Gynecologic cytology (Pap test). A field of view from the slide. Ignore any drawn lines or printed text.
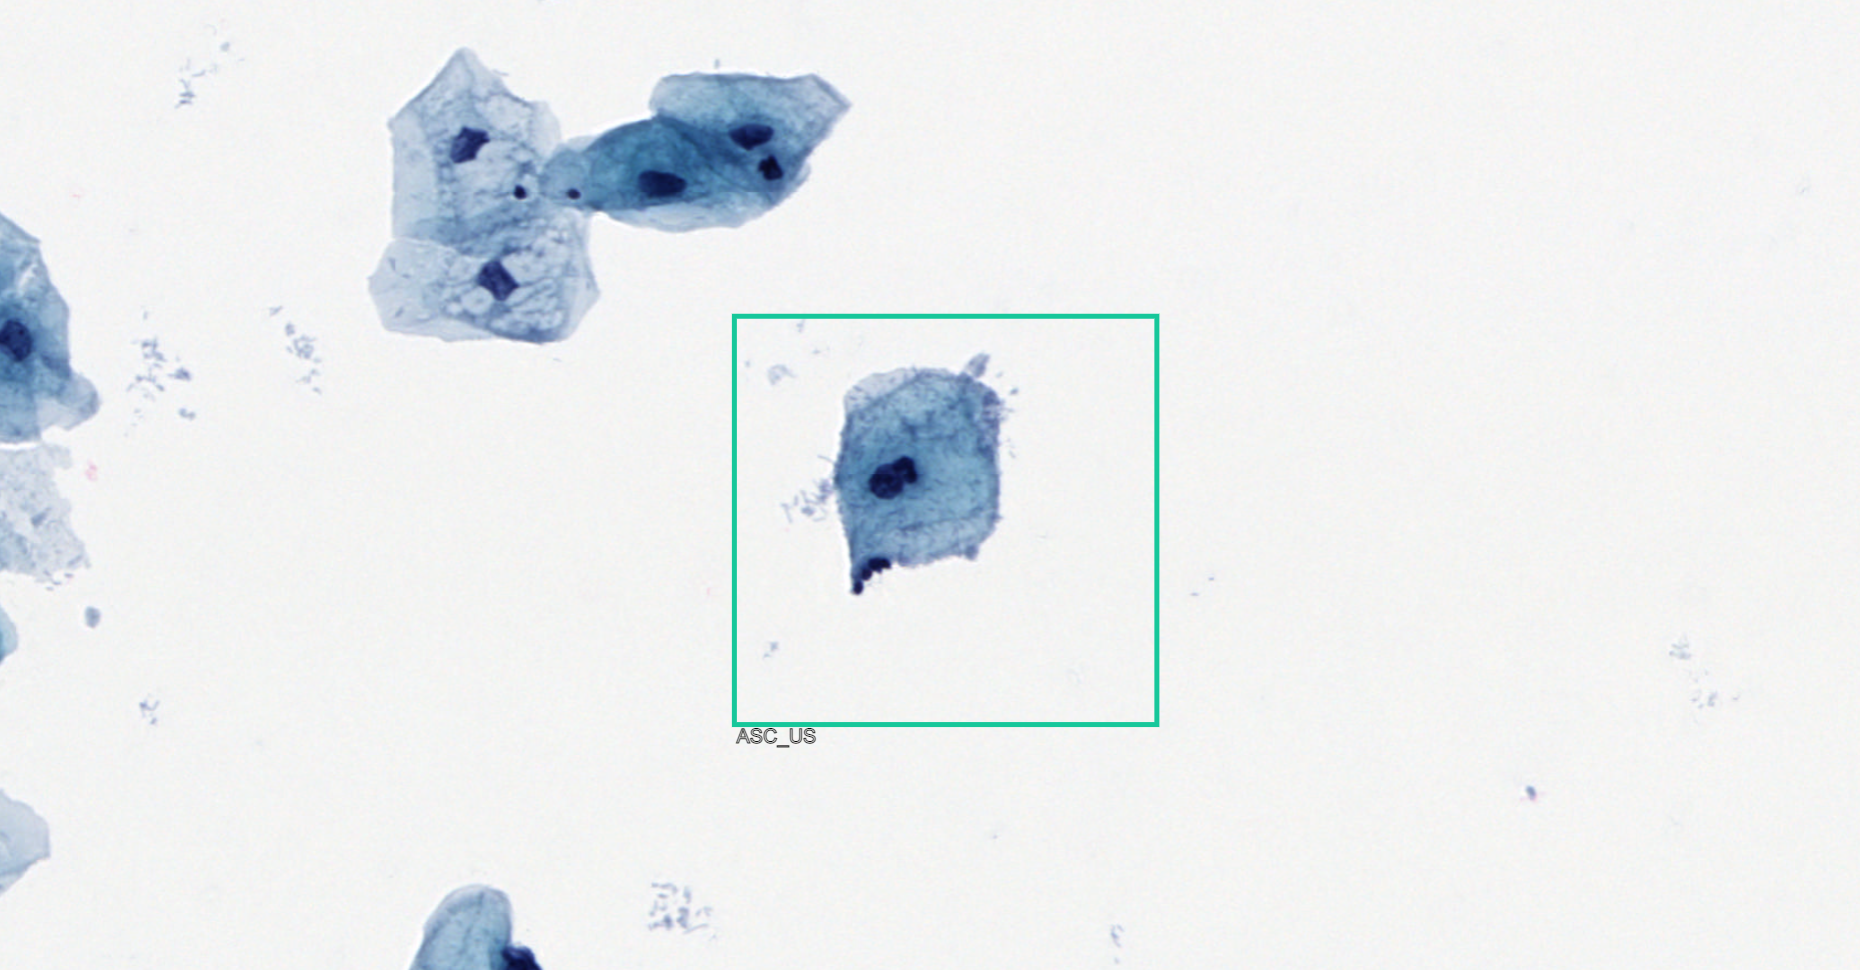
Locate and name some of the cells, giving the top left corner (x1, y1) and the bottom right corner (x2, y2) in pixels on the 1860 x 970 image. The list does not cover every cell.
Intermediate squamous cell(s) at x1=302, y1=26, x2=609, y2=375